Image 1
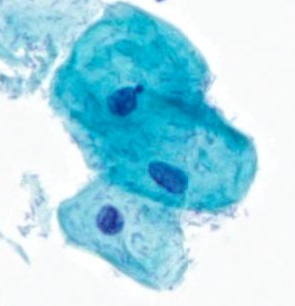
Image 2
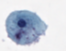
Gynecologic cytology (Pap test).
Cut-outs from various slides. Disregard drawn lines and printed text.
Image 1: intermediate squamous cell(s)
Image 2: squamous metaplasia